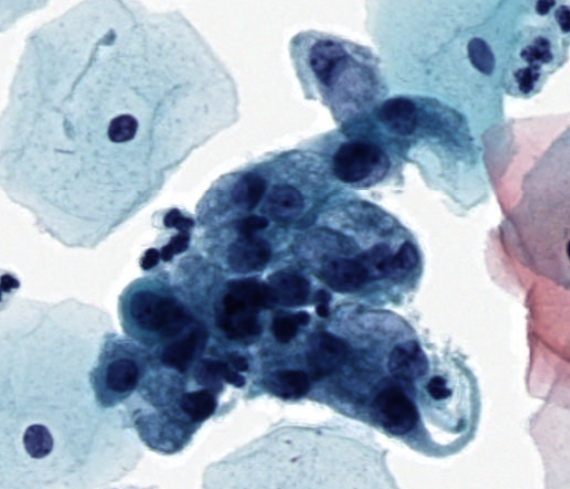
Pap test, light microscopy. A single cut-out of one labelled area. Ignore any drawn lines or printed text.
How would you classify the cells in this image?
Read as endometrial cells.